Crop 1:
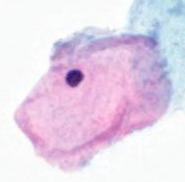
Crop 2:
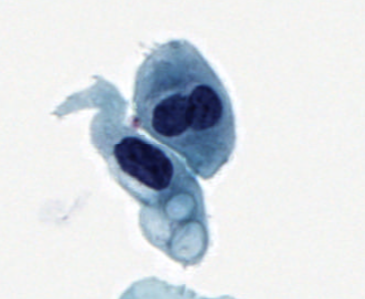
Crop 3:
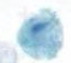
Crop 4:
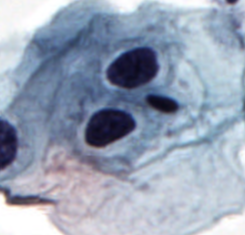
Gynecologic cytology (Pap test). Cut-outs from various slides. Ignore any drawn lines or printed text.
Crop 1: superficial squamous cell(s)
Crop 2: ASC-H
Crop 3: Trichomonas vaginalis
Crop 4: LSIL